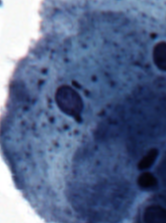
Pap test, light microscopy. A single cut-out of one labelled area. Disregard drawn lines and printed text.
Intermediate squamous cell(s). Category: normal cellular component.